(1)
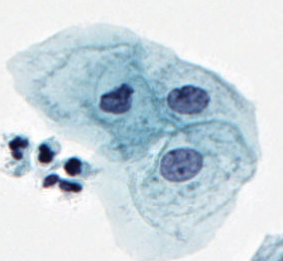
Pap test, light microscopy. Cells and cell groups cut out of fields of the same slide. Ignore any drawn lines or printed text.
{"finding": "intermediate squamous cell(s)", "category": "normal cellular component"}
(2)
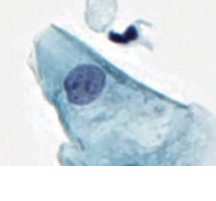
{"finding": "intermediate squamous cell(s)", "category": "normal cellular component"}